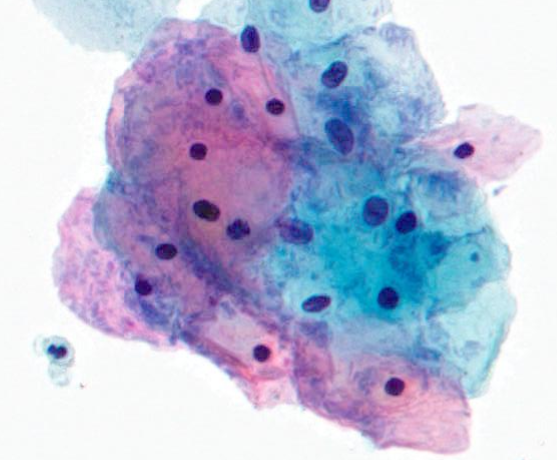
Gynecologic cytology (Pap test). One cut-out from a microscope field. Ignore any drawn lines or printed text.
Interpretation: shift in flora suggestive of bacterial vaginosis.